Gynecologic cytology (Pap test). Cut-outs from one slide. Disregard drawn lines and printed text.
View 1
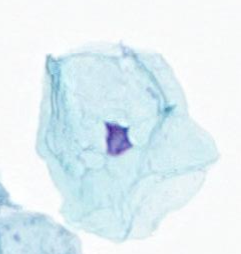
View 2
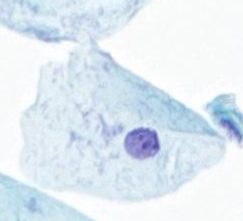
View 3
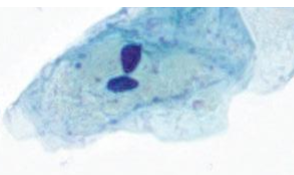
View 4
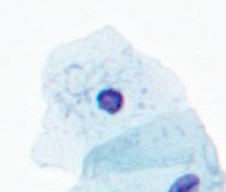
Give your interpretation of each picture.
View 1: ASC-US
View 2: ASC-US
View 3: LSIL
View 4: ASC-US